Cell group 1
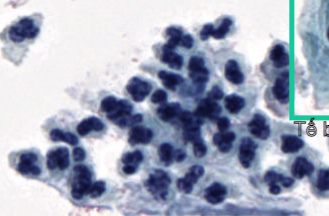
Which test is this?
Cervical Pap test under the microscope.
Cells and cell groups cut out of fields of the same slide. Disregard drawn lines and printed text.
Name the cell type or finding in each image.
Read as neutrophil(s).
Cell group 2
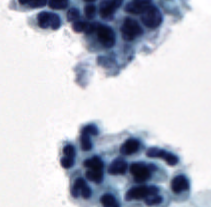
Read as neutrophil(s).
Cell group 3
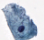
Interpretation: intermediate squamous cell(s).
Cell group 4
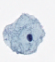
The finding here is intermediate squamous cell(s).